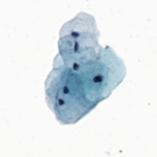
Cervical cytology, Papanicolaou stain.
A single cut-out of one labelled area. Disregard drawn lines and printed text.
The finding here is superficial squamous cell(s).